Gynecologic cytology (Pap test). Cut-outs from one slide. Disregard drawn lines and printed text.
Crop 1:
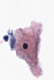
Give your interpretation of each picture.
This shows superficial squamous cell(s).
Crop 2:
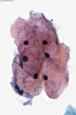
Read as superficial squamous cell(s).
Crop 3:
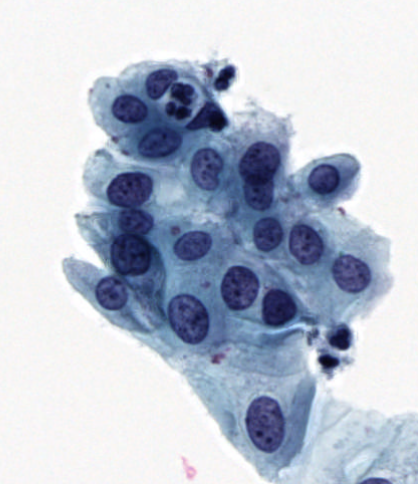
Interpretation: low-grade squamous intraepithelial lesion (LSIL).
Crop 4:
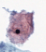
This shows superficial squamous cell(s).